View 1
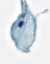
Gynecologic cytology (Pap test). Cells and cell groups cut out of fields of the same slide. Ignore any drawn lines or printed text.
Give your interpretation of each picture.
The finding here is intermediate squamous cell(s).
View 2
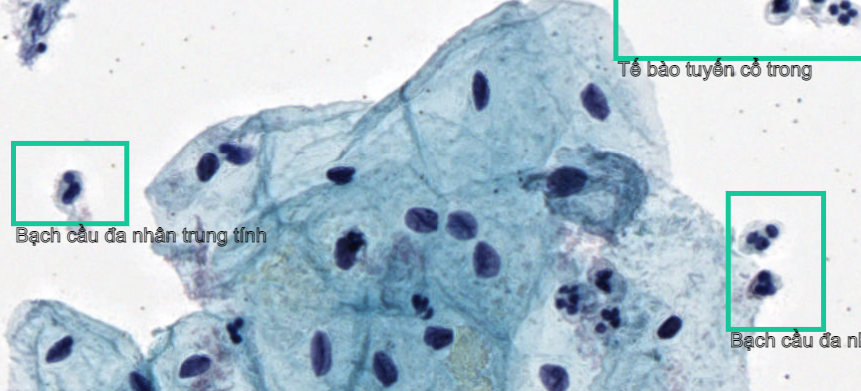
This shows intermediate squamous cell(s).
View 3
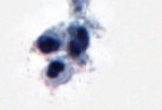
Read as neutrophil(s).
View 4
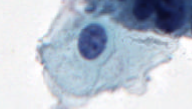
The finding here is intermediate squamous cell(s).
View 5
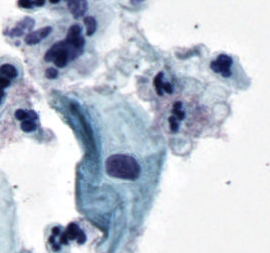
Seen here: intermediate squamous cell(s) (category: normal cellular component).
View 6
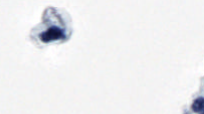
The finding here is neutrophil(s).
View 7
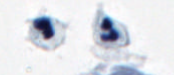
Read as neutrophil(s).
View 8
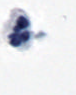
The finding here is neutrophil(s).